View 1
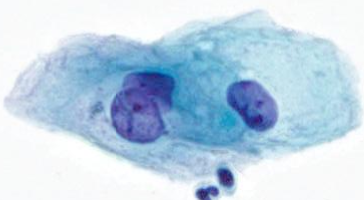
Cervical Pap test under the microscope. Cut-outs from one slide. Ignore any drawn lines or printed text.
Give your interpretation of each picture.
LSIL.
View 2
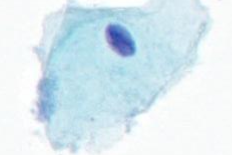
Interpretation: intermediate squamous cell(s).
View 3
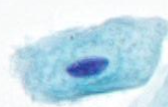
Intermediate squamous cell(s).
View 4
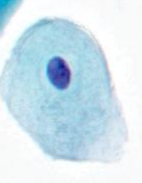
The finding here is intermediate squamous cell(s).
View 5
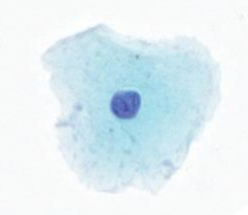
This shows intermediate squamous cell(s).
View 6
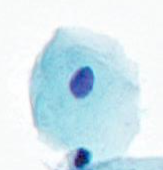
Read as intermediate squamous cell(s).
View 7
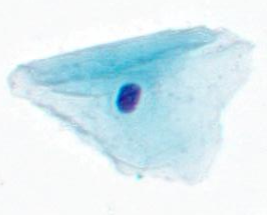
Intermediate squamous cell(s).
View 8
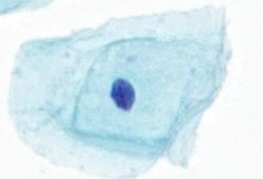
Read as intermediate squamous cell(s).